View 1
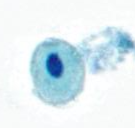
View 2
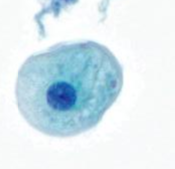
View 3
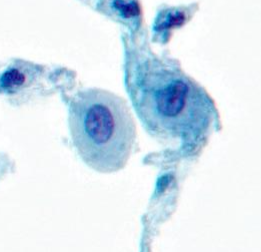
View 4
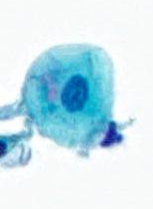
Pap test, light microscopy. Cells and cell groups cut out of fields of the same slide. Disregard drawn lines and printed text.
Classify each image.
View 1: squamous metaplasia
View 2: squamous metaplasia
View 3: parabasal cell(s)
View 4: squamous metaplasia